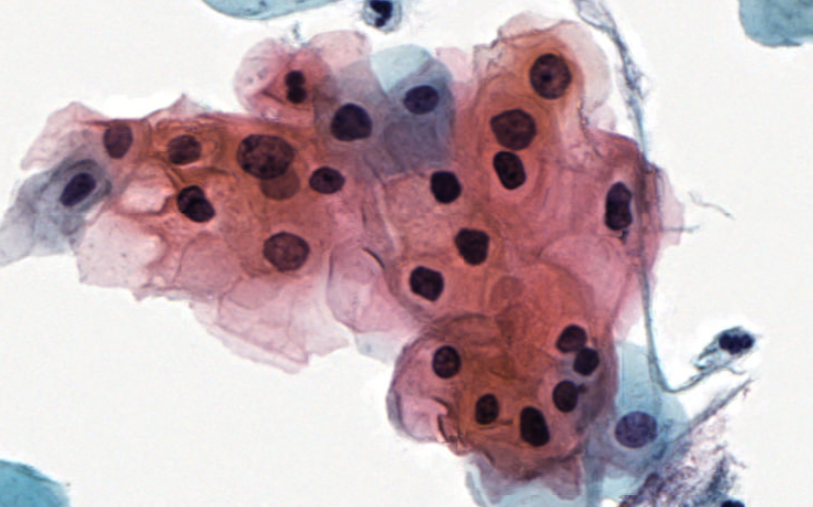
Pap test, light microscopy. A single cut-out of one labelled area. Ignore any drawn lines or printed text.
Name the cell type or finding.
Seen here: LSIL (category: epithelial cell abnormality, squamous).